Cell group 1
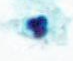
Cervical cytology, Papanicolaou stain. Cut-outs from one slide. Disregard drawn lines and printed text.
{"finding": "neutrophil(s)"}
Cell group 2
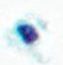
{"finding": "neutrophil(s)"}
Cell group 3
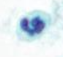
{"finding": "neutrophil(s)"}
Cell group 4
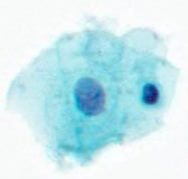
{"finding": "intermediate squamous cell(s)", "category": "normal cellular component"}
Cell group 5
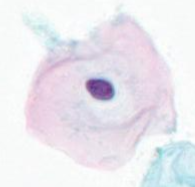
{"finding": "superficial squamous cell(s)", "category": "normal cellular component"}
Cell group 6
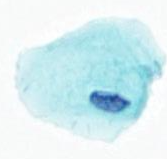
{"finding": "intermediate squamous cell(s)", "category": "normal cellular component"}
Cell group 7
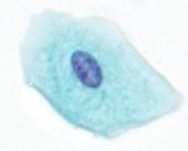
{"finding": "intermediate squamous cell(s)", "category": "normal cellular component"}
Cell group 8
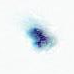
{"finding": "neutrophil(s)"}